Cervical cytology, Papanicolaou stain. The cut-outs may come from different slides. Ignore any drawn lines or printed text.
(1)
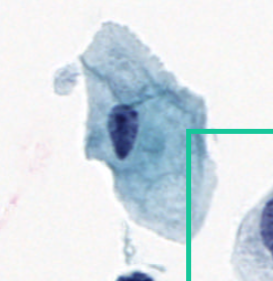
{"finding": "intermediate squamous cell(s)", "category": "normal cellular component"}
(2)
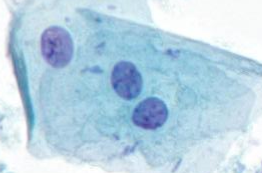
{"finding": "intermediate squamous cell(s)", "category": "normal cellular component"}
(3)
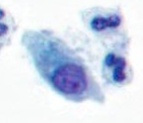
{"finding": "endocervical cell(s)", "category": "normal cellular component"}